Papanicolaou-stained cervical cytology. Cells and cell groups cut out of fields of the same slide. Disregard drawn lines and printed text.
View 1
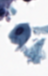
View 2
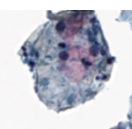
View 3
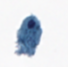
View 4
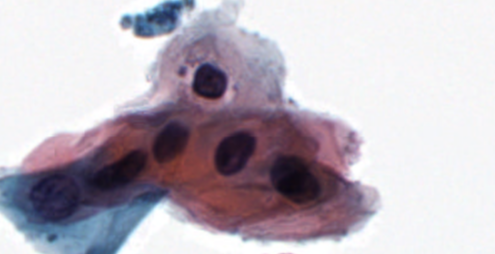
View 1: squamous metaplasia
View 2: Gardnerella vaginalis
View 3: squamous metaplasia
View 4: ASC-US